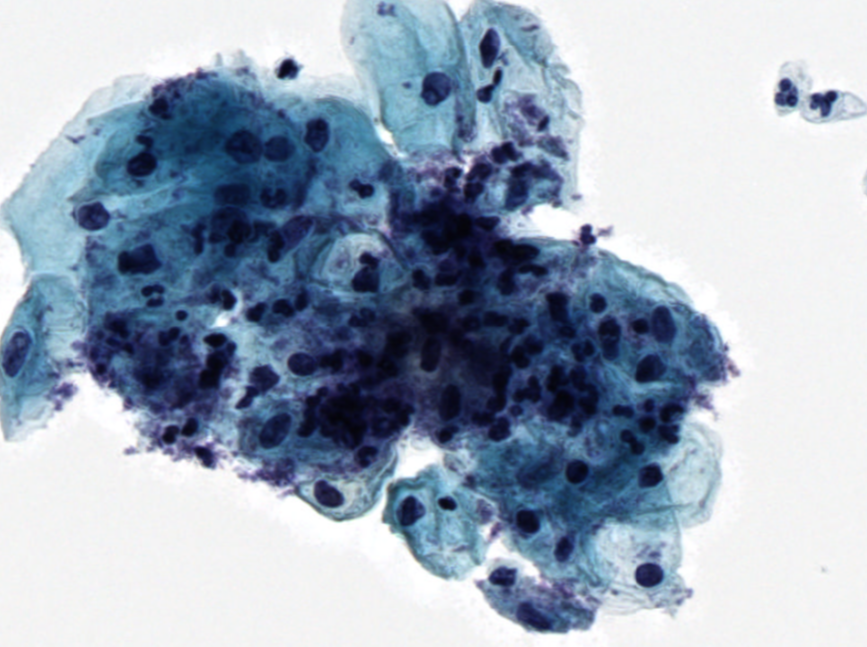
Cervical cytology, Papanicolaou stain.
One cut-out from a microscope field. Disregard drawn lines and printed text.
Fungal organisms morphologically consistent with Candida spp. Category: organism.